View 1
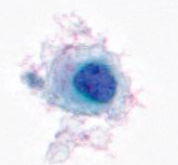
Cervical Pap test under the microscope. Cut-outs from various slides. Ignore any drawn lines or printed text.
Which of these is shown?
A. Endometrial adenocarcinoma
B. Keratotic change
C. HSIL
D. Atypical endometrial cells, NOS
C. HSIL
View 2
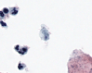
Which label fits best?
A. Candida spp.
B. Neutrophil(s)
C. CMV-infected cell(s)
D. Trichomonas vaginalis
D. Trichomonas vaginalis
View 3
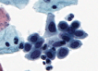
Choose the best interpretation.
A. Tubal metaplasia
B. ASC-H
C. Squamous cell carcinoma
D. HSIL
D. HSIL